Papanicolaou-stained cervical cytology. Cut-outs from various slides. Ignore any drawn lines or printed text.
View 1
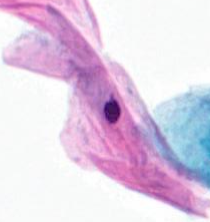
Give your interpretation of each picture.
The finding here is superficial squamous cell(s).
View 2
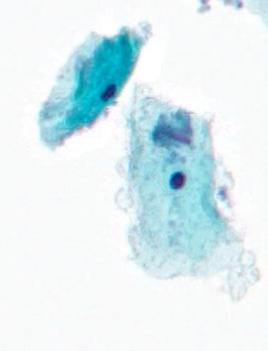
Superficial squamous cell(s).
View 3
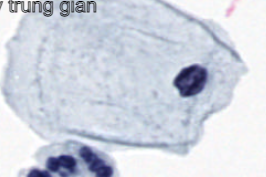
The finding here is intermediate squamous cell(s).
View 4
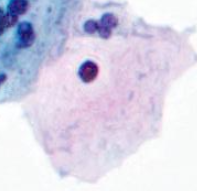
Superficial squamous cell(s). Category: normal cellular component.
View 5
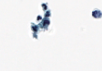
The finding here is polymorphonuclear neutrophil(s).